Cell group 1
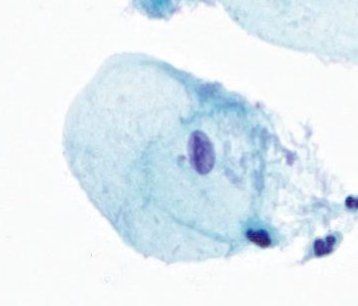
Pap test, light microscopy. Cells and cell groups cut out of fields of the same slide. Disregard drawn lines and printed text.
Finding: intermediate squamous cell(s)
Category: normal cellular component
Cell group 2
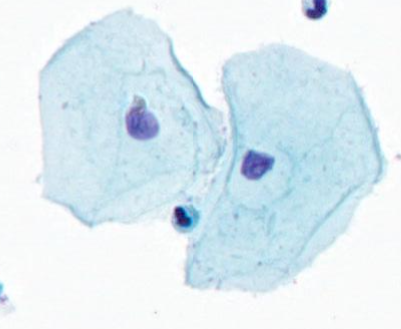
Finding: intermediate squamous cell(s)
Category: normal cellular component
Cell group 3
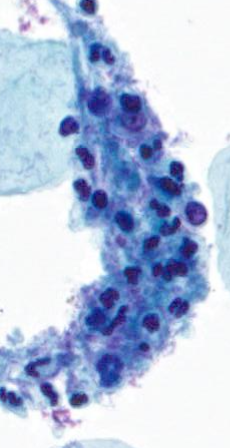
Finding: polymorphonuclear neutrophil(s)
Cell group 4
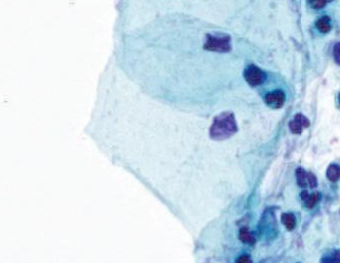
Finding: intermediate squamous cell(s)
Category: normal cellular component